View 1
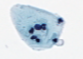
Gynecologic cytology (Pap test).
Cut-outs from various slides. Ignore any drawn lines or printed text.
Finding: superficial squamous cell(s)
Category: normal cellular component
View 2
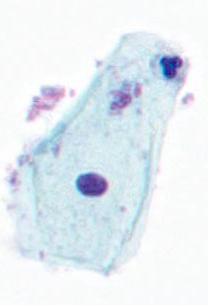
Finding: intermediate squamous cell(s)
Category: normal cellular component
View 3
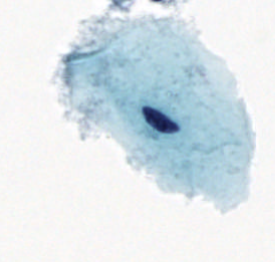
Finding: intermediate squamous cell(s)
Category: normal cellular component
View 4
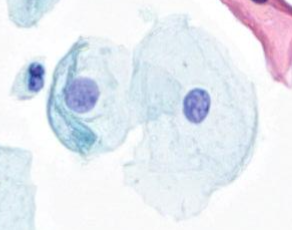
Finding: intermediate squamous cell(s)
Category: normal cellular component
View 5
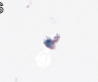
Finding: Trichomonas vaginalis
Category: organism